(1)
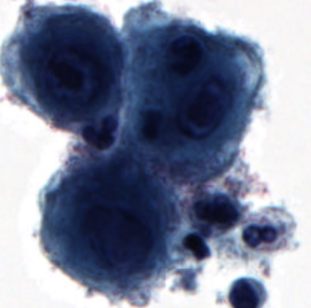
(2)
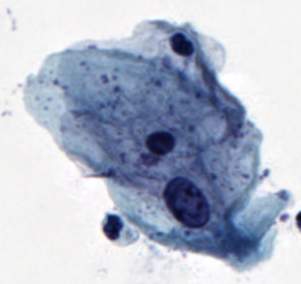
Pap test, light microscopy.
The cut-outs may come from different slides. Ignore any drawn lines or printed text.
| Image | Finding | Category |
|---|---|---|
| 1 | cellular changes consistent with herpes simplex virus | organism |
| 2 | ASC-US | epithelial cell abnormality, squamous |